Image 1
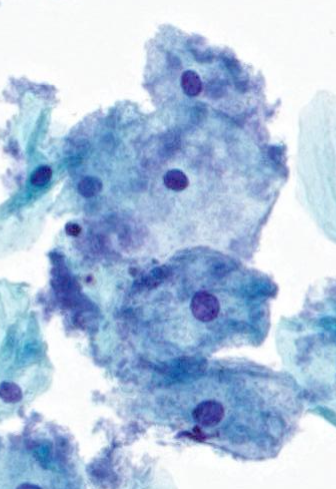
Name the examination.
Papanicolaou-stained cervical cytology.
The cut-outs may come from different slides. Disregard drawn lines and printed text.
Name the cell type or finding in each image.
Gardnerella vaginalis.
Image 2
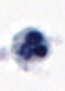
This shows neutrophil(s).
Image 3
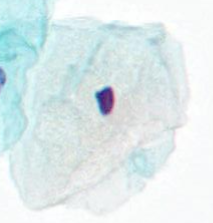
Superficial squamous cell(s). Category: normal cellular component.